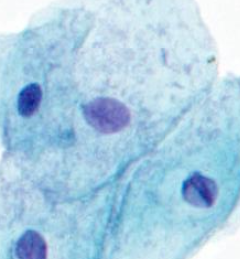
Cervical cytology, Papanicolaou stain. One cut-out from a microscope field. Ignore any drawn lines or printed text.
Shift in flora suggestive of bacterial vaginosis.